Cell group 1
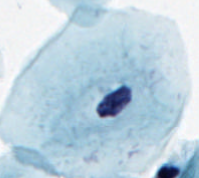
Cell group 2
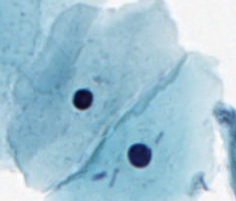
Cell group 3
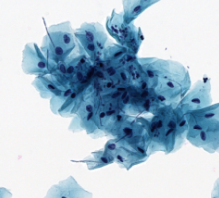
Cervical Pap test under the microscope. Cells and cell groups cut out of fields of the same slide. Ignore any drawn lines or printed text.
Cell group 1: intermediate squamous cell(s)
Cell group 2: superficial squamous cell(s)
Cell group 3: fungal organisms morphologically consistent with Candida spp.